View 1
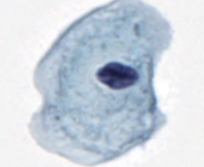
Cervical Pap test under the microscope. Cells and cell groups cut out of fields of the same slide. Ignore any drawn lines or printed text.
Finding: intermediate squamous cell(s)
Category: normal cellular component
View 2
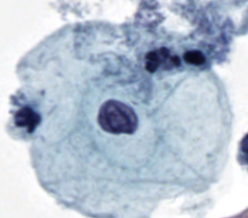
Finding: intermediate squamous cell(s)
Category: normal cellular component
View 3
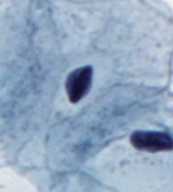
Finding: superficial squamous cell(s)
Category: normal cellular component
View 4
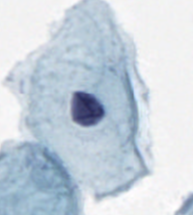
Finding: intermediate squamous cell(s)
Category: normal cellular component